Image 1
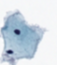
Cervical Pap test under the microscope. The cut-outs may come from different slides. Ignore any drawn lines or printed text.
Superficial squamous cell(s).
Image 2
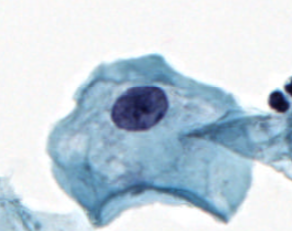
ASC-US. Category: epithelial cell abnormality, squamous.
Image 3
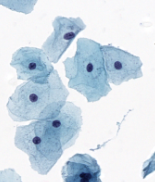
Interpretation: intermediate squamous cell(s).
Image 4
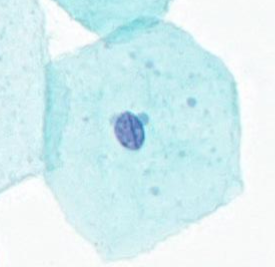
Intermediate squamous cell(s). Category: normal cellular component.
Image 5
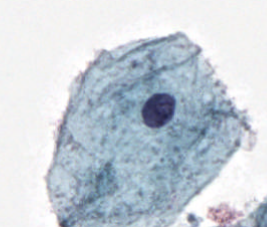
Interpretation: intermediate squamous cell(s).
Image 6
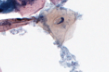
Keratotic change. Category: non-neoplastic finding.
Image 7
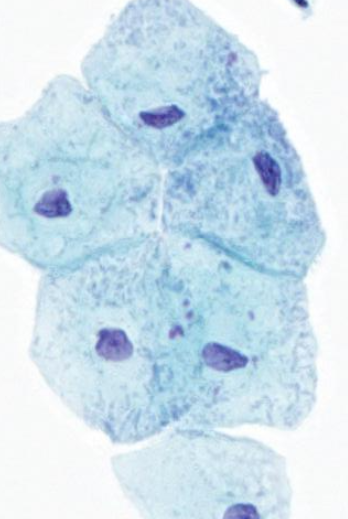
This shows Gardnerella vaginalis (shift in flora suggestive of bacterial vaginosis).
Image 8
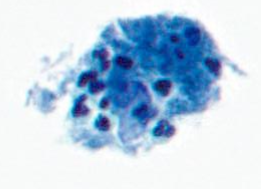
Polymorphonuclear neutrophil(s).